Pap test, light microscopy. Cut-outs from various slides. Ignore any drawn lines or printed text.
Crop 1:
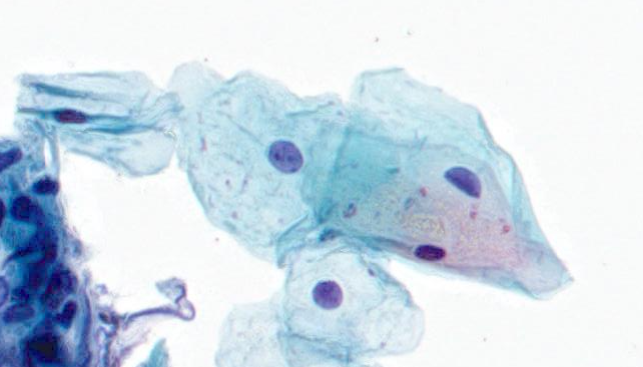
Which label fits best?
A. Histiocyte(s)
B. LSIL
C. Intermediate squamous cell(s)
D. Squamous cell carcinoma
C. Intermediate squamous cell(s)
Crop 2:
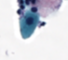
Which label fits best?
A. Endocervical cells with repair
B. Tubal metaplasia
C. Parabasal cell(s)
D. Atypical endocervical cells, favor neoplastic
C. Parabasal cell(s)
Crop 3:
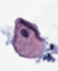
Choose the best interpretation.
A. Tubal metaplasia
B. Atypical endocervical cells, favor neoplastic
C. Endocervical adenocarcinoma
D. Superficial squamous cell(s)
D. Superficial squamous cell(s)